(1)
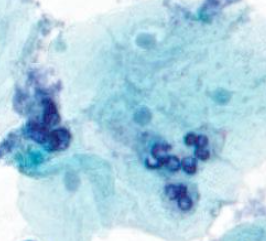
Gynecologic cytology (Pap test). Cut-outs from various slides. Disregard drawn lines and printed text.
Read as Gardnerella vaginalis (shift in flora suggestive of bacterial vaginosis).
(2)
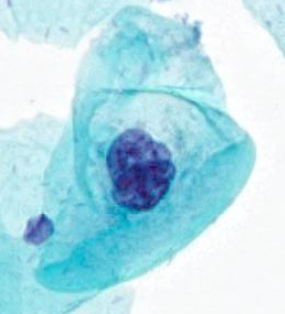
LSIL. Category: epithelial cell abnormality, squamous.
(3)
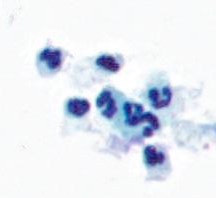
The finding here is neutrophil(s).
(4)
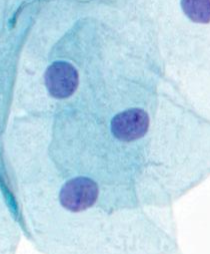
This shows intermediate squamous cell(s).
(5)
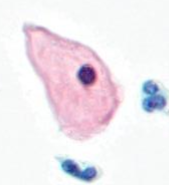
Seen here: superficial squamous cell(s) (category: normal cellular component).